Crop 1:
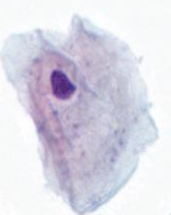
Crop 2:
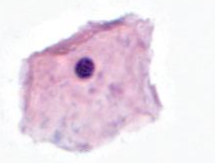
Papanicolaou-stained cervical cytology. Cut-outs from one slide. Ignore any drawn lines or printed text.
{"crop_1": "intermediate squamous cell(s)", "crop_2": "superficial squamous cell(s)"}